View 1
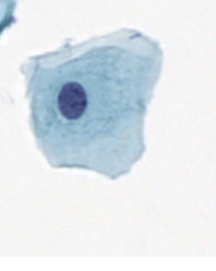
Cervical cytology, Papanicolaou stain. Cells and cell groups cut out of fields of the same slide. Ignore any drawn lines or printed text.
{"finding": "intermediate squamous cell(s)", "category": "normal cellular component"}
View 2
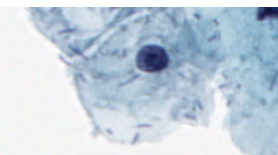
{"finding": "intermediate squamous cell(s)", "category": "normal cellular component"}
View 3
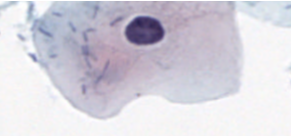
{"finding": "intermediate squamous cell(s)", "category": "normal cellular component"}
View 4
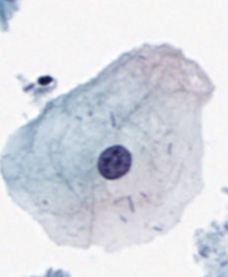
{"finding": "intermediate squamous cell(s)", "category": "normal cellular component"}
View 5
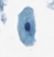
{"finding": "squamous metaplasia", "category": "non-neoplastic finding"}
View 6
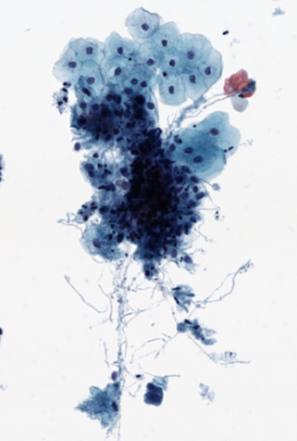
{"finding": "Candida spp.", "category": "organism"}
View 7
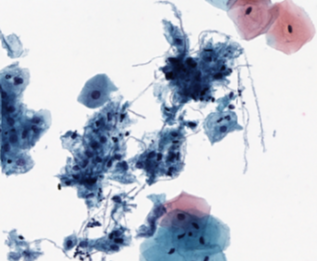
{"finding": "Candida spp.", "category": "organism"}
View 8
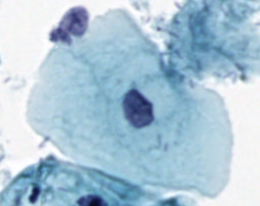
{"finding": "intermediate squamous cell(s)", "category": "normal cellular component"}